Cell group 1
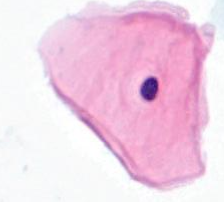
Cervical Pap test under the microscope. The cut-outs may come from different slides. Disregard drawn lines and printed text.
The finding here is superficial squamous cell(s).
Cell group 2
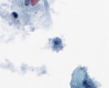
The finding here is Trichomonas vaginalis.
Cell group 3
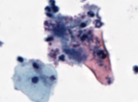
Gardnerella vaginalis.
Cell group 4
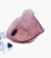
The finding here is superficial squamous cell(s).
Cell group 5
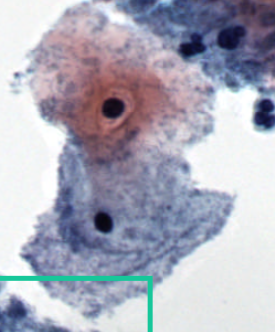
Read as Gardnerella vaginalis.
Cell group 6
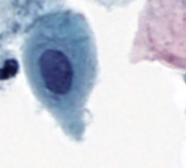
Read as squamous metaplasia.